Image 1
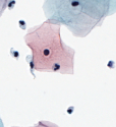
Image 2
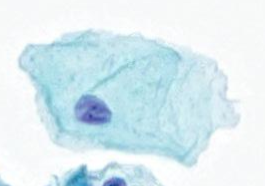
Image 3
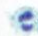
Papanicolaou-stained cervical cytology.
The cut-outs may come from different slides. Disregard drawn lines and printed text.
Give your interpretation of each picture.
Image 1: superficial squamous cell(s)
Image 2: intermediate squamous cell(s)
Image 3: polymorphonuclear neutrophil(s)